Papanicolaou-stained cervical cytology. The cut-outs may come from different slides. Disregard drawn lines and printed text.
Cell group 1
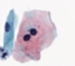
Finding: atypical squamous cells of undetermined significance (ASC-US)
Category: epithelial cell abnormality, squamous
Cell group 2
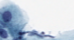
Finding: fungal organisms morphologically consistent with Candida spp.
Category: organism